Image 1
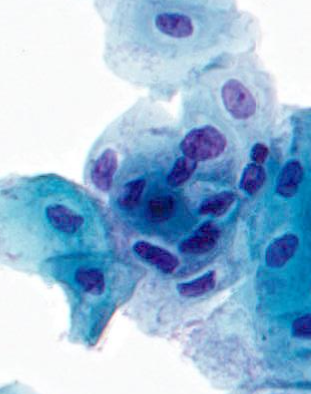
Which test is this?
Pap test, light microscopy.
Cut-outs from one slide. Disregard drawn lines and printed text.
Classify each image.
This shows low-grade squamous intraepithelial lesion (LSIL).
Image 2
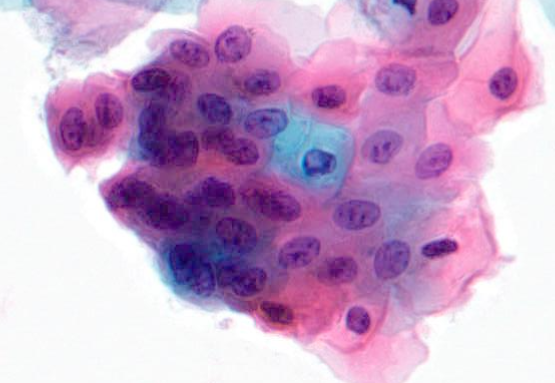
Atypical squamous cells of undetermined significance (ASC-US).
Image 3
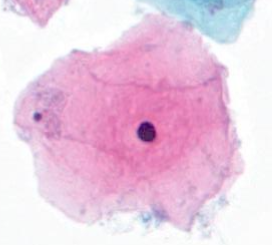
This shows superficial squamous cell(s).
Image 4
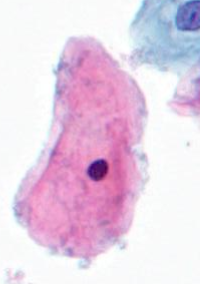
Read as superficial squamous cell(s).
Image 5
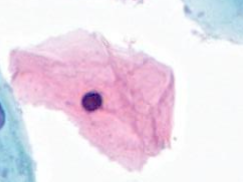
Superficial squamous cell(s). Category: normal cellular component.
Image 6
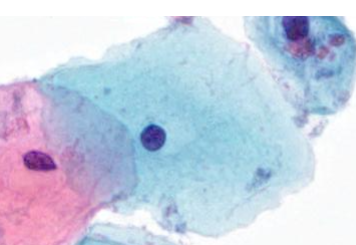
Interpretation: superficial squamous cell(s).